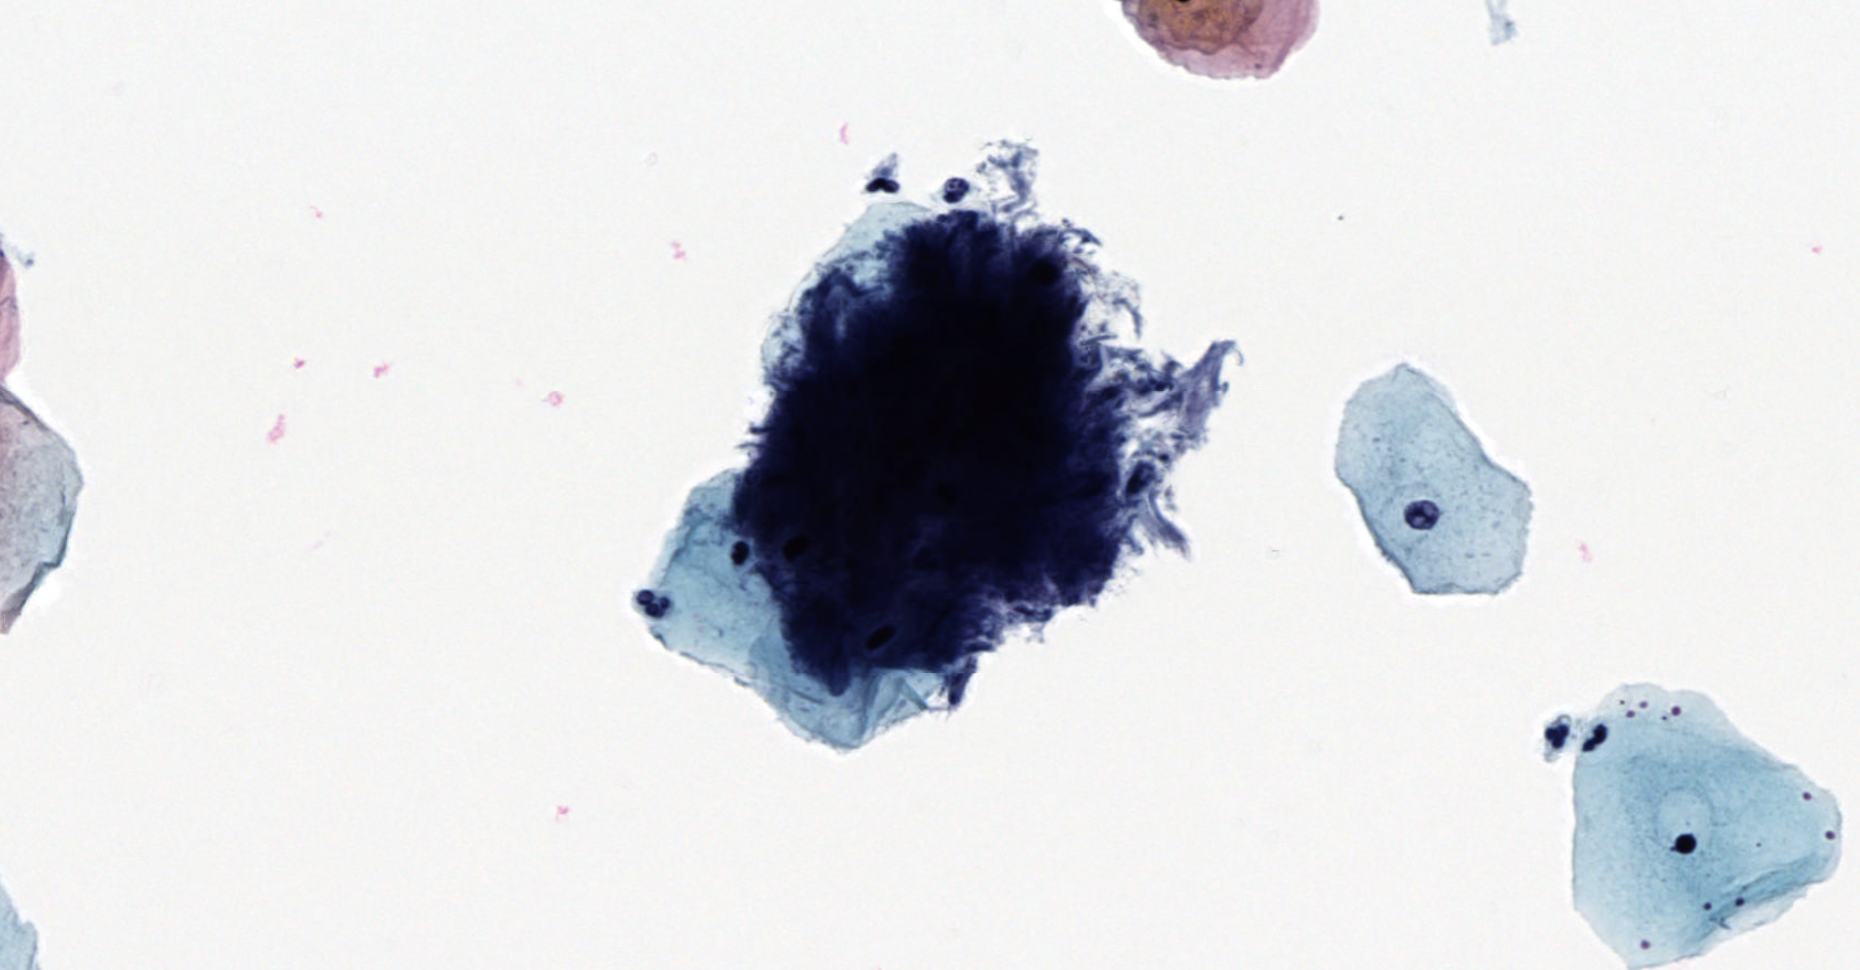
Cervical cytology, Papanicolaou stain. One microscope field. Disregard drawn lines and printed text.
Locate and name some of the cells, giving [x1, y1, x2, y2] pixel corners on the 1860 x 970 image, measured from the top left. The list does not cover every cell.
Bacteria morphologically consistent with Actinomyces spp. at [590, 165, 1241, 740]
Intermediate squamous cell(s) at [1274, 316, 1582, 630]
Superficial squamous cell(s) at [1541, 648, 1860, 970]